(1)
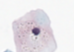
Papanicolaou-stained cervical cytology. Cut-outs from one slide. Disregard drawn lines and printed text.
Superficial squamous cell(s).
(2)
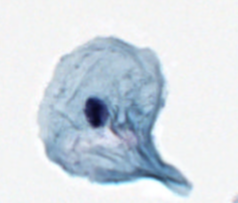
Interpretation: superficial squamous cell(s).
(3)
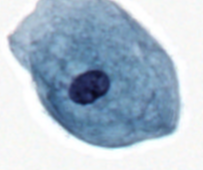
Intermediate squamous cell(s).
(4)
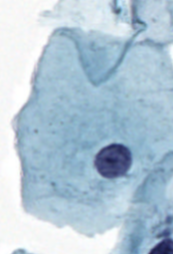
The finding here is intermediate squamous cell(s).
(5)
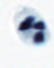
Neutrophil(s).